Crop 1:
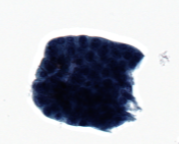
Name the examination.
Gynecologic cytology (Pap test).
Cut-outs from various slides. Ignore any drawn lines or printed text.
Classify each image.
Seen here: atypical glandular cells, favor neoplastic (category: epithelial cell abnormality, glandular).
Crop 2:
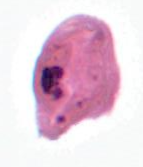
This shows superficial squamous cell(s).
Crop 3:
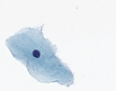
Interpretation: intermediate squamous cell(s).
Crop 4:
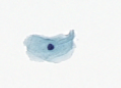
Interpretation: intermediate squamous cell(s).
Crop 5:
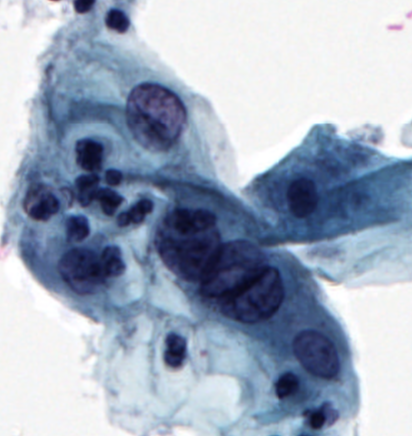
Interpretation: ASC-H.